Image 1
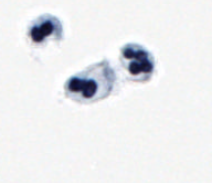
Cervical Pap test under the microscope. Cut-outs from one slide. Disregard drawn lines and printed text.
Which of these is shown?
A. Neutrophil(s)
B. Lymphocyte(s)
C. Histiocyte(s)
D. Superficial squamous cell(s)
A. Neutrophil(s)
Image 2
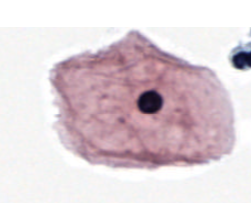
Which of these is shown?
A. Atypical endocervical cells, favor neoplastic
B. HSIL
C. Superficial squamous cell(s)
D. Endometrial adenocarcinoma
C. Superficial squamous cell(s)
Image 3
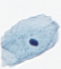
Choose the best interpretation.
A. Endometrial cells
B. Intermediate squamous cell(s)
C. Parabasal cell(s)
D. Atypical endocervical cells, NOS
B. Intermediate squamous cell(s)